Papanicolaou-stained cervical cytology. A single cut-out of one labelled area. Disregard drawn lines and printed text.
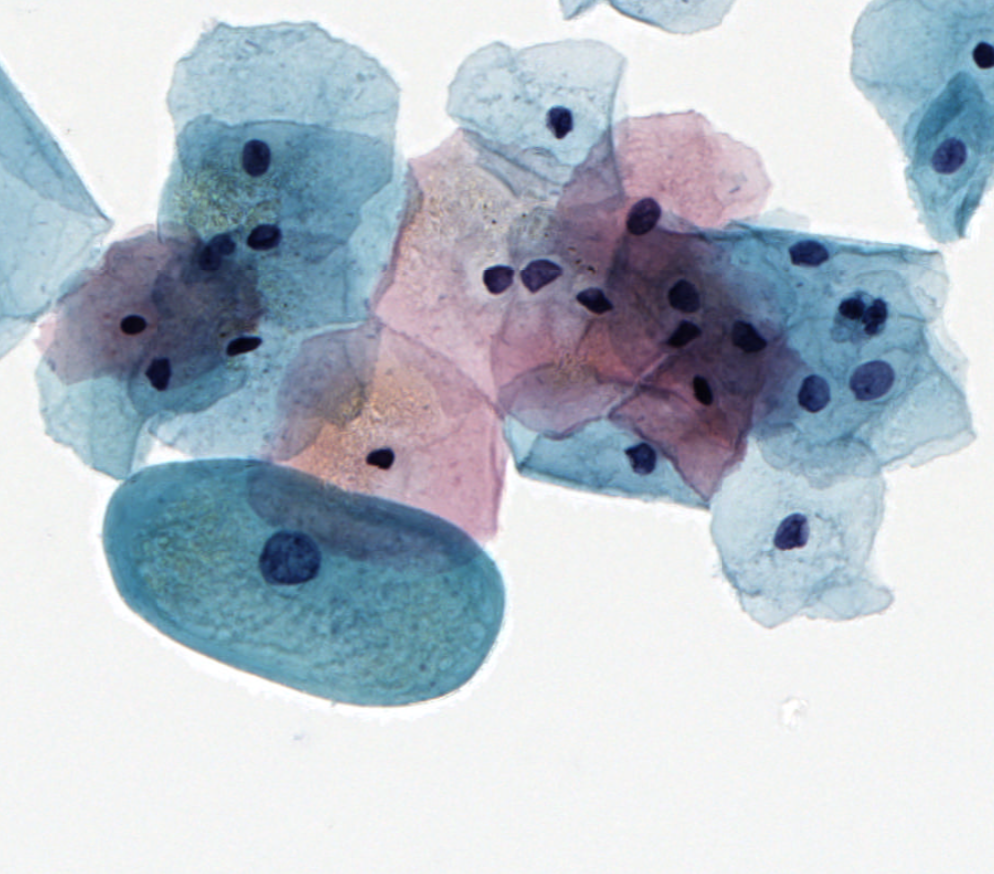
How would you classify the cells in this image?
Seen here: intermediate squamous cell(s) (category: normal cellular component).